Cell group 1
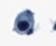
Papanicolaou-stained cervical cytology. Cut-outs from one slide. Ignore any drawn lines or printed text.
Finding: atypical squamous cells, cannot exclude HSIL (ASC-H)
Category: epithelial cell abnormality, squamous
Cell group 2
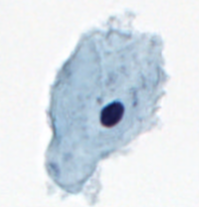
Finding: intermediate squamous cell(s)
Category: normal cellular component
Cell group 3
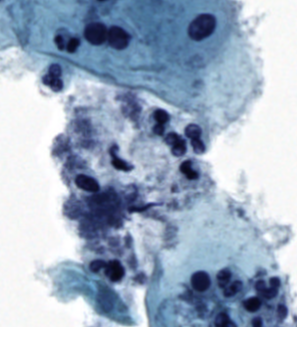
Finding: shift in flora suggestive of bacterial vaginosis
Category: organism
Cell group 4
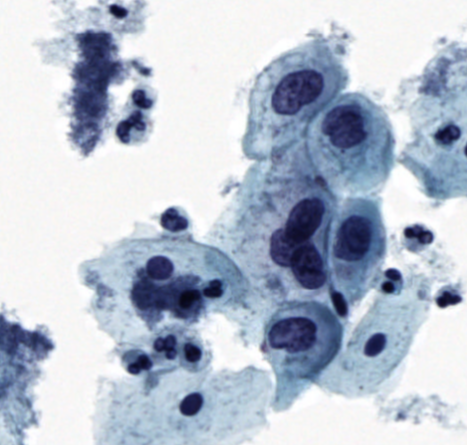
Finding: atypical squamous cells, cannot exclude HSIL (ASC-H)
Category: epithelial cell abnormality, squamous